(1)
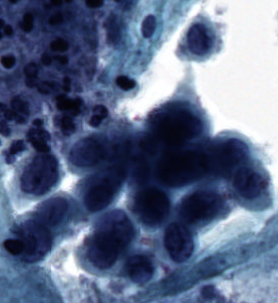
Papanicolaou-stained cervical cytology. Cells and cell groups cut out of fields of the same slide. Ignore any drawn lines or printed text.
{"finding": "HSIL", "category": "epithelial cell abnormality, squamous"}
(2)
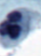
{"finding": "neutrophil(s)"}
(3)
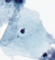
{"finding": "superficial squamous cell(s)", "category": "normal cellular component"}
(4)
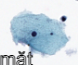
{"finding": "superficial squamous cell(s)", "category": "normal cellular component"}
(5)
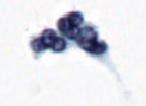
{"finding": "neutrophil(s)"}